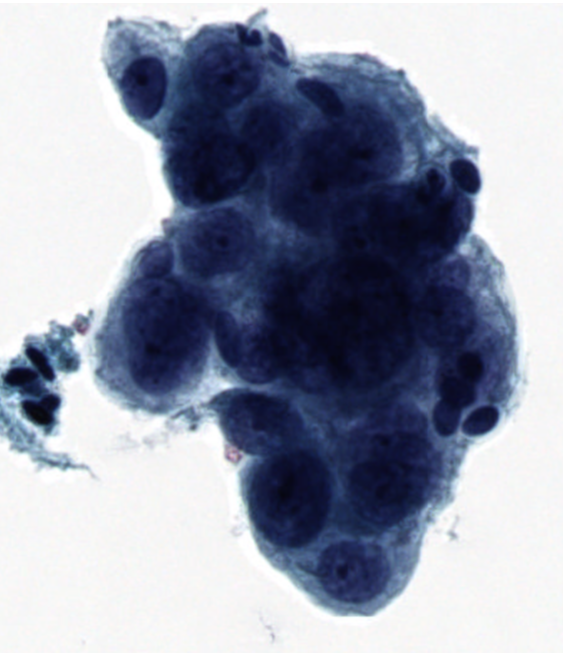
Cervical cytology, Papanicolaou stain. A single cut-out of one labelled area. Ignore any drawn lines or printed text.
Finding: adenocarcinoma in situ
Category: epithelial cell abnormality, glandular